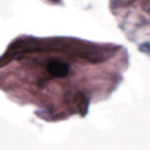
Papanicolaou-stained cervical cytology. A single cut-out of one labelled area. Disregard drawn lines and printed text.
This shows superficial squamous cell(s).